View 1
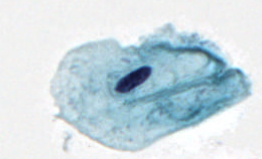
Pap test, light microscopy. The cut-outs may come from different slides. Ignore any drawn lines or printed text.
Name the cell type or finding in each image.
Interpretation: intermediate squamous cell(s).
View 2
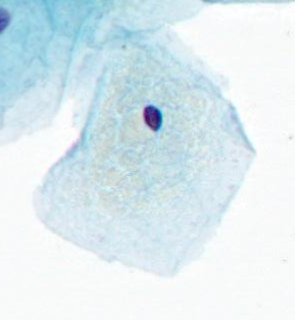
The finding here is superficial squamous cell(s).
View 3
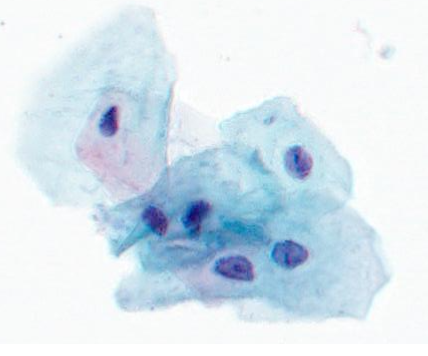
Intermediate squamous cell(s). Category: normal cellular component.
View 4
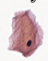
Superficial squamous cell(s). Category: normal cellular component.
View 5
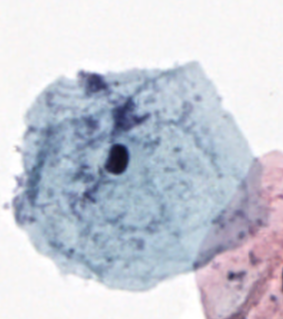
Superficial squamous cell(s).